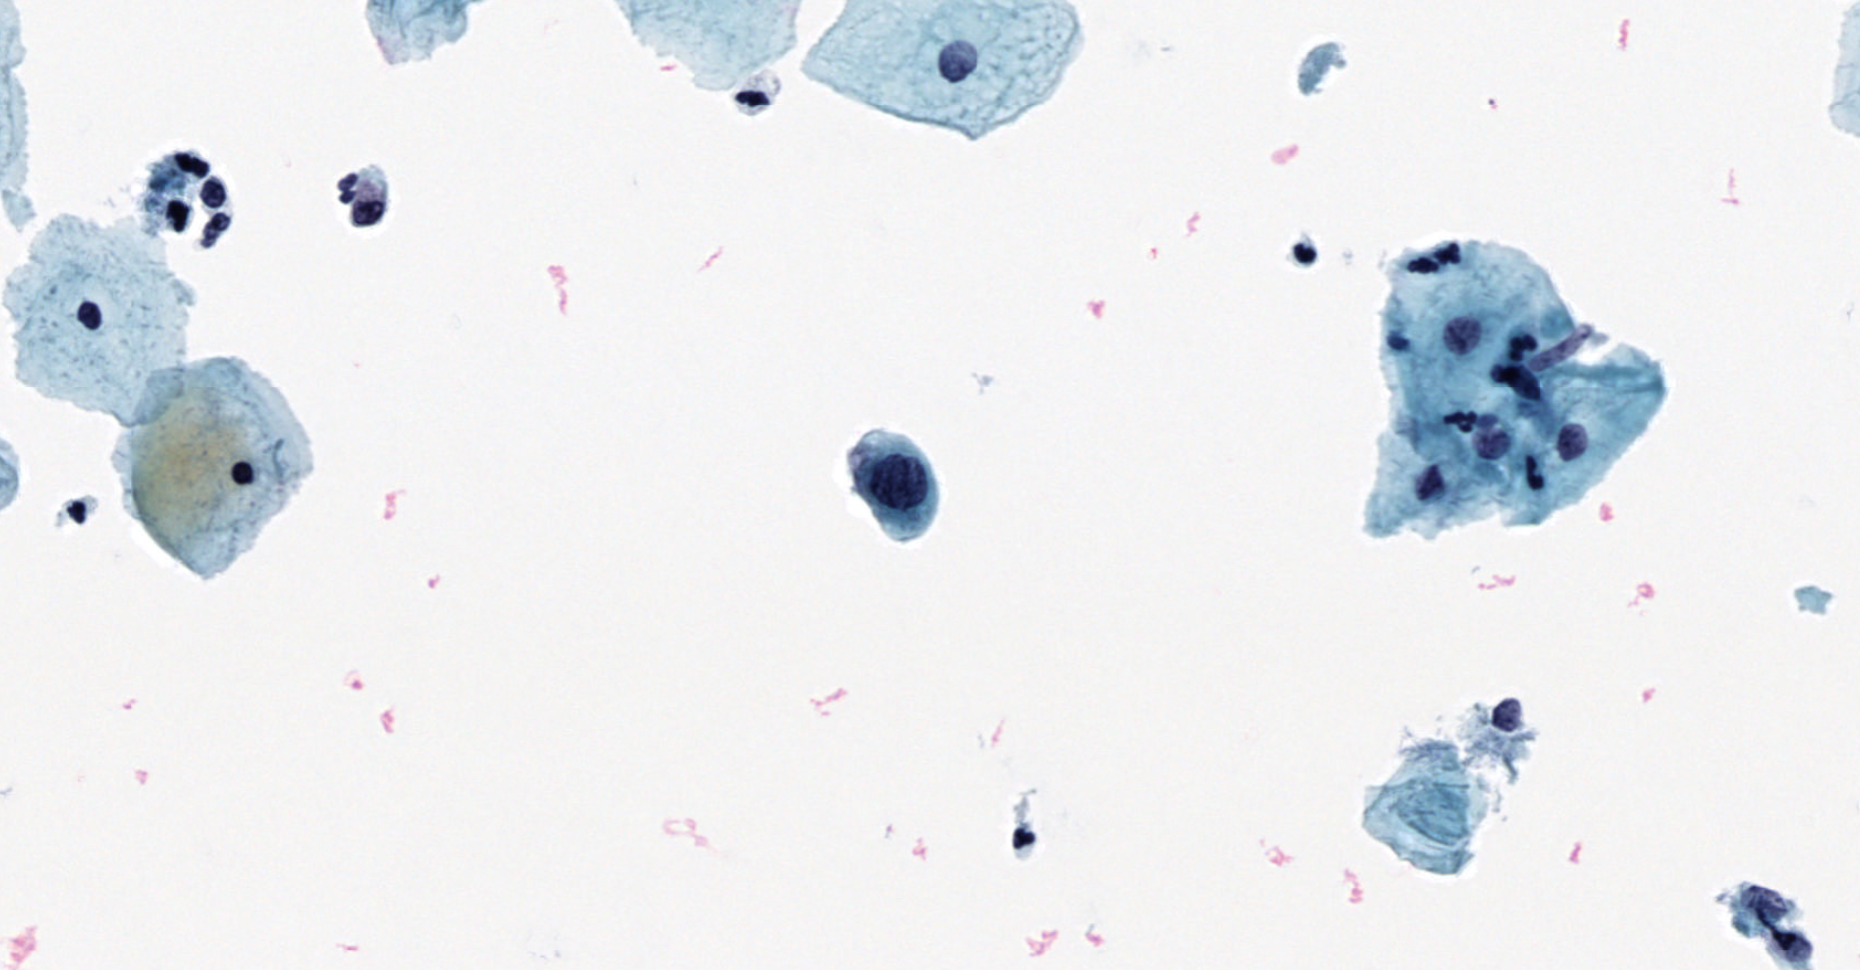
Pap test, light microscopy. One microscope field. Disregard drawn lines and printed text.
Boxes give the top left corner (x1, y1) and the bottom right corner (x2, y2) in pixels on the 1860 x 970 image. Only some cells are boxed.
1. Superficial squamous cell(s): x1=0, y1=204, x2=369, y2=567
2. Atypical squamous cells, cannot exclude HSIL (ASC-H): x1=734, y1=392, x2=1007, y2=641
3. Intermediate squamous cell(s): x1=1302, y1=204, x2=1740, y2=528